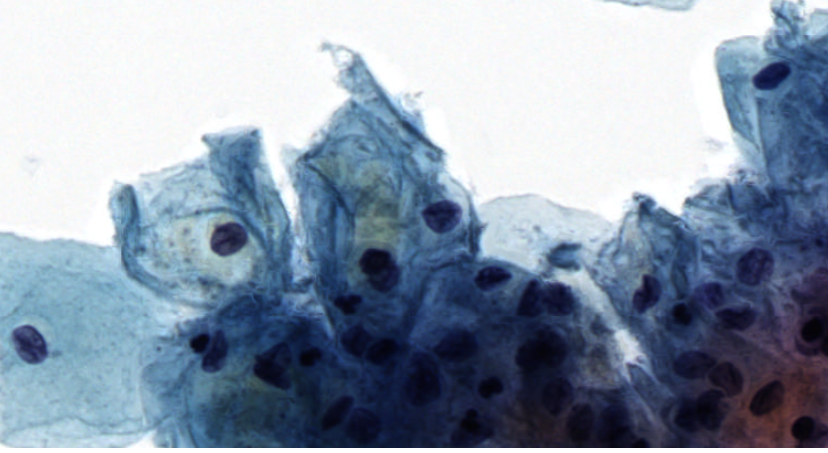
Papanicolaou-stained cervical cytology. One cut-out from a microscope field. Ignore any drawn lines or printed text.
{"finding": "intermediate squamous cell(s)", "category": "normal cellular component"}